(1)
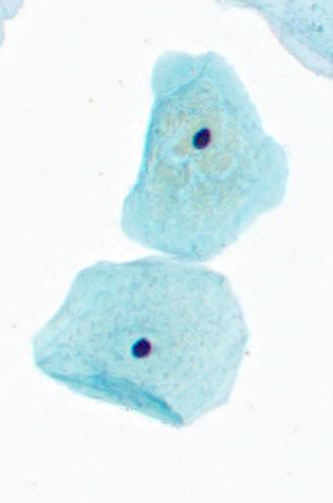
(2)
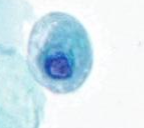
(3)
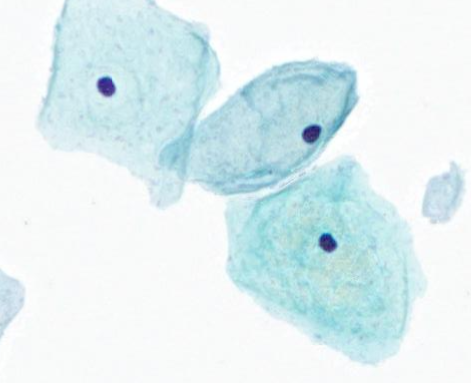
Pap test, light microscopy.
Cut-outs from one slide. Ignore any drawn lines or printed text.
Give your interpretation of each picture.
Image 1: superficial squamous cell(s)
Image 2: parabasal cell(s)
Image 3: superficial squamous cell(s)